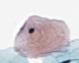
Papanicolaou-stained cervical cytology.
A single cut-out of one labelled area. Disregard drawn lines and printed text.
Finding: superficial squamous cell(s)
Category: normal cellular component